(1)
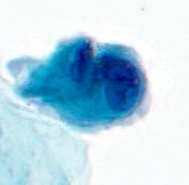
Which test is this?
Cervical cytology, Papanicolaou stain.
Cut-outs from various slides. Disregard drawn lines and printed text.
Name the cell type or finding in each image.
Atypical squamous cells of undetermined significance (ASC-US).
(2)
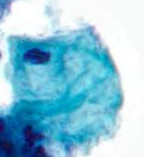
Interpretation: superficial squamous cell(s).
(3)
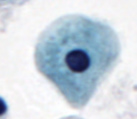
Interpretation: superficial squamous cell(s).
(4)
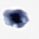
ASC-H.
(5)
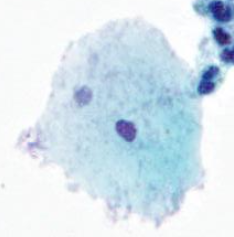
The finding here is superficial squamous cell(s).
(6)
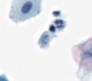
This shows Trichomonas vaginalis.